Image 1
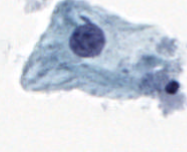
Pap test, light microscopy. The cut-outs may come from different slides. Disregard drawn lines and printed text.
Seen here: intermediate squamous cell(s) (category: normal cellular component).
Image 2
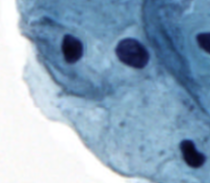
This shows intermediate squamous cell(s).
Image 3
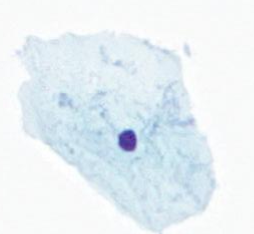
Interpretation: intermediate squamous cell(s).
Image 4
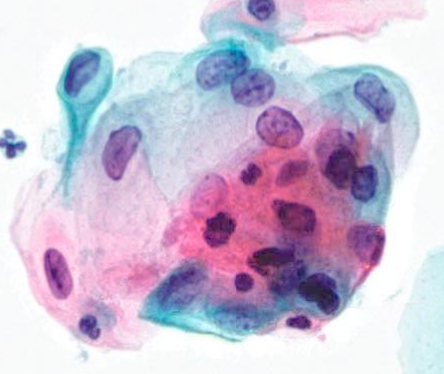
Interpretation: squamous cell(s) with repair.